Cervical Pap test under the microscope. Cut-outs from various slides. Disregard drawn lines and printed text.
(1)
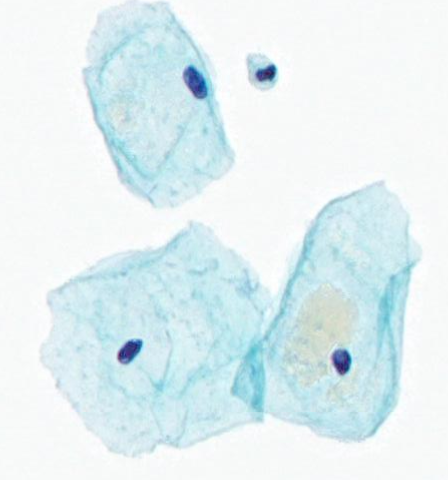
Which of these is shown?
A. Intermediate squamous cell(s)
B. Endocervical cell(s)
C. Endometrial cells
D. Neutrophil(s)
A. Intermediate squamous cell(s)
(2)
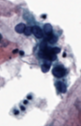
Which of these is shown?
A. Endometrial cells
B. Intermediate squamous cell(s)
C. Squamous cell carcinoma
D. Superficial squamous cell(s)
A. Endometrial cells
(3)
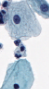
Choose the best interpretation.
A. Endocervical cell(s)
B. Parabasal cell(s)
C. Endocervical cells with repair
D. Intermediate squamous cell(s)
D. Intermediate squamous cell(s)